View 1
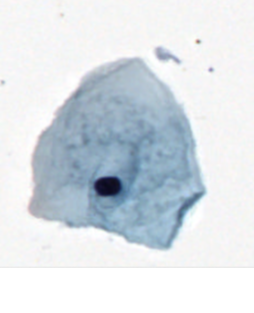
Pap test, light microscopy.
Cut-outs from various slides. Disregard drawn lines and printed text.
Finding: superficial squamous cell(s)
Category: normal cellular component
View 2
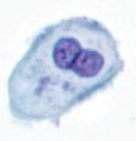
Finding: atypical squamous cells of undetermined significance (ASC-US)
Category: epithelial cell abnormality, squamous
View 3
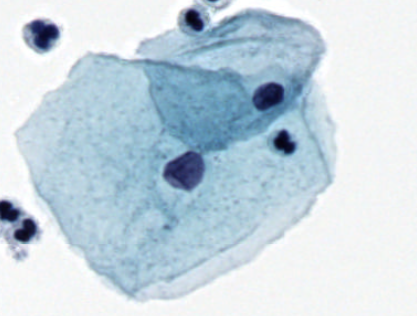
Finding: intermediate squamous cell(s)
Category: normal cellular component
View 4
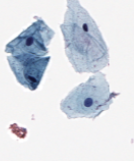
Finding: intermediate squamous cell(s)
Category: normal cellular component
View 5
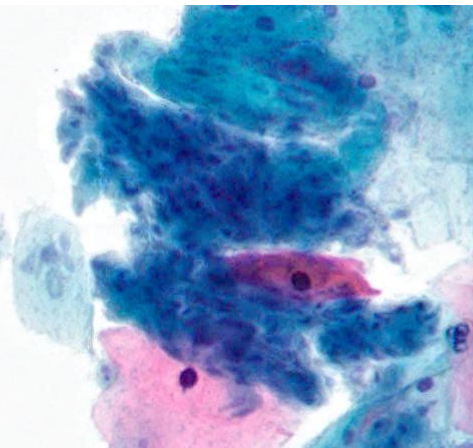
Finding: Trichomonas vaginalis
Category: organism
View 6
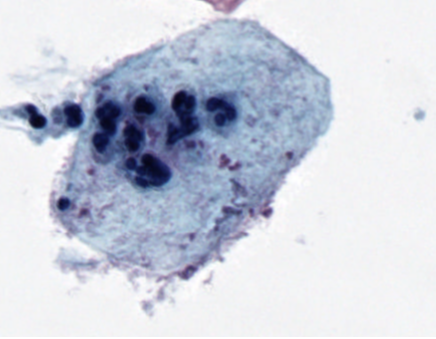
Finding: intermediate squamous cell(s)
Category: normal cellular component
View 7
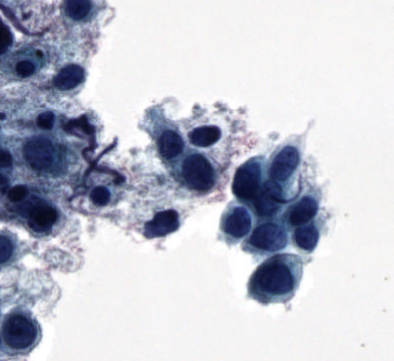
Finding: squamous cell carcinoma (SCC)
Category: epithelial cell abnormality, squamous
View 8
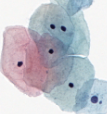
Finding: superficial squamous cell(s)
Category: normal cellular component